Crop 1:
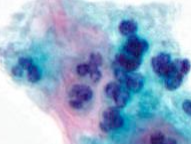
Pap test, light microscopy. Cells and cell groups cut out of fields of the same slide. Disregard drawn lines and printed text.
The finding here is polymorphonuclear neutrophil(s).
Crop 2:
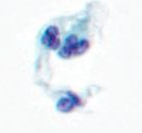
This shows polymorphonuclear neutrophil(s).
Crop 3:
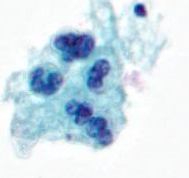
Polymorphonuclear neutrophil(s).
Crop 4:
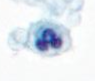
The finding here is polymorphonuclear neutrophil(s).